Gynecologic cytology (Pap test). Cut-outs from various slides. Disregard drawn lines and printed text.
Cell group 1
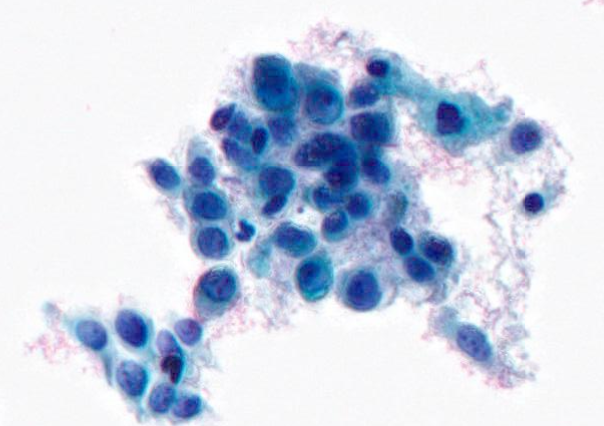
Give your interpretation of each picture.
Seen here: HSIL (category: epithelial cell abnormality, squamous).
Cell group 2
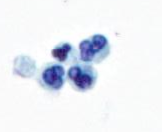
Interpretation: neutrophil(s).
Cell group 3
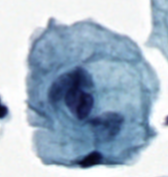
Intermediate squamous cell(s).
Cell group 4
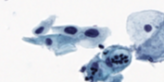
ASC-H.